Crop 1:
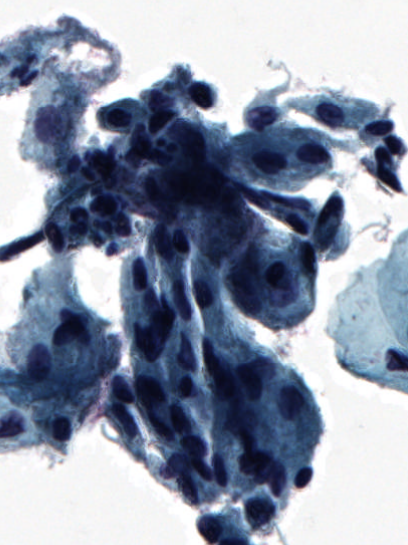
Pap test, light microscopy.
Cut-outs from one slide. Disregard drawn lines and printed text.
Seen here: high-grade squamous intraepithelial lesion (HSIL) (category: epithelial cell abnormality, squamous).
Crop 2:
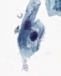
The finding here is atypical squamous cells of undetermined significance (ASC-US).
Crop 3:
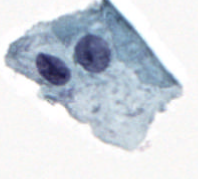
This shows intermediate squamous cell(s).
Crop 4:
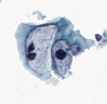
This shows low-grade squamous intraepithelial lesion (LSIL).
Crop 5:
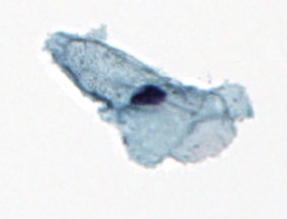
This shows intermediate squamous cell(s).
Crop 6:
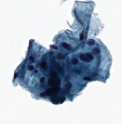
Atypical squamous cells of undetermined significance (ASC-US). Category: epithelial cell abnormality, squamous.